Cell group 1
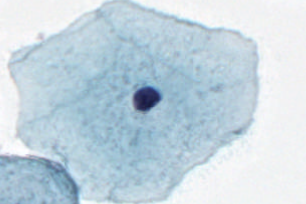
Cervical Pap test under the microscope.
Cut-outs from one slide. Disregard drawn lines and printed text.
The finding here is superficial squamous cell(s).
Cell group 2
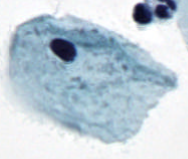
Seen here: superficial squamous cell(s) (category: normal cellular component).
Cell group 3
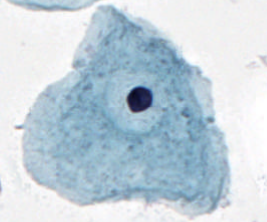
Superficial squamous cell(s). Category: normal cellular component.
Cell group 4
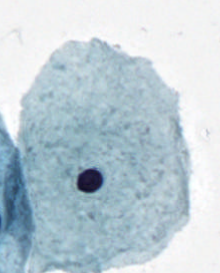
The finding here is superficial squamous cell(s).